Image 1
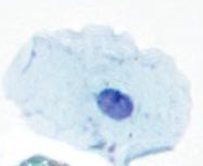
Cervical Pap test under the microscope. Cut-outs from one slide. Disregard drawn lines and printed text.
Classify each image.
This shows intermediate squamous cell(s).
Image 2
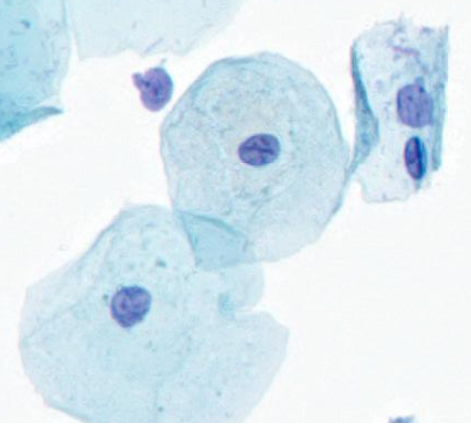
This shows intermediate squamous cell(s).
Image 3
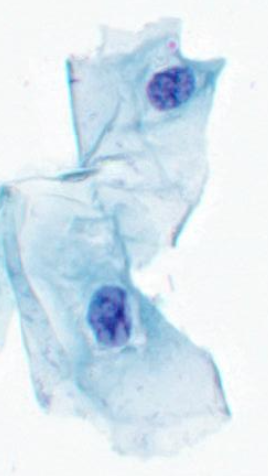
Read as intermediate squamous cell(s).